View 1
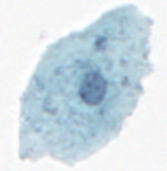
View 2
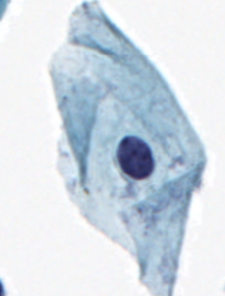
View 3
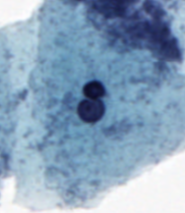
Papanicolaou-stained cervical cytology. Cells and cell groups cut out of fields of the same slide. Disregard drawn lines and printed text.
View 1: intermediate squamous cell(s)
View 2: intermediate squamous cell(s)
View 3: superficial squamous cell(s)